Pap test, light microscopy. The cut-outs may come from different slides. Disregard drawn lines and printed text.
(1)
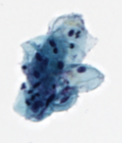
Finding: Candida spp.
Category: organism
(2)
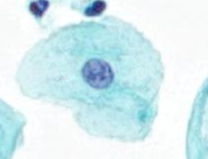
Finding: intermediate squamous cell(s)
Category: normal cellular component
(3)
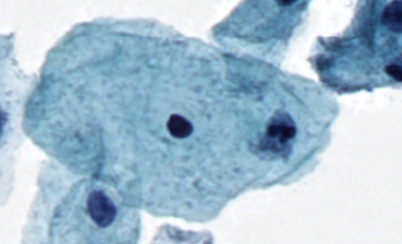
Finding: superficial squamous cell(s)
Category: normal cellular component
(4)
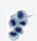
Finding: neutrophil(s)
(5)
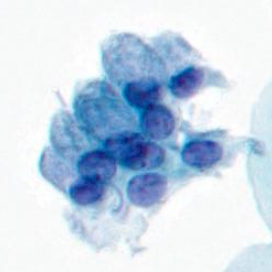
Finding: endocervical glandular cell(s)
Category: normal cellular component
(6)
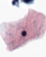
Finding: superficial squamous cell(s)
Category: normal cellular component